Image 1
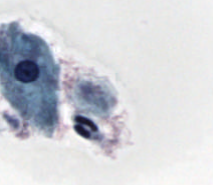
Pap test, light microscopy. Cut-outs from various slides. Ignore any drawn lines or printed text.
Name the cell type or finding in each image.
Read as Trichomonas vaginalis.
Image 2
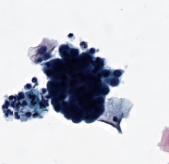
This shows endometrial cells.
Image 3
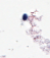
This shows lymphocyte(s).